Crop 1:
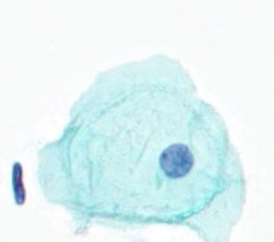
Pap test, light microscopy.
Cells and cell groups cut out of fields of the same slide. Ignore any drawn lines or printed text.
Intermediate squamous cell(s). Category: normal cellular component.
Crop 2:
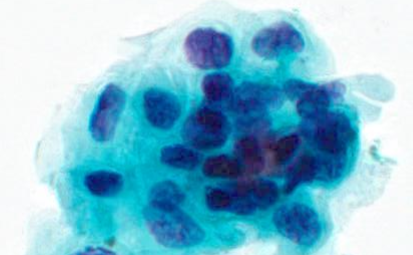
Read as atypical squamous cells, cannot exclude HSIL (ASC-H).
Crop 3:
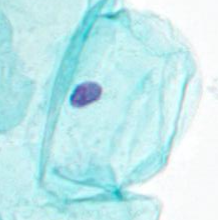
Intermediate squamous cell(s). Category: normal cellular component.
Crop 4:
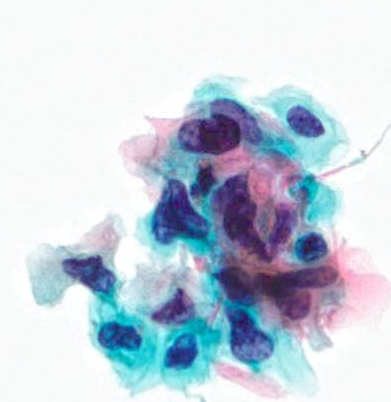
This shows HSIL.